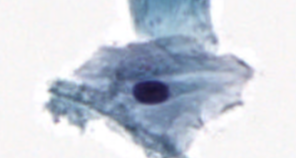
Gynecologic cytology (Pap test).
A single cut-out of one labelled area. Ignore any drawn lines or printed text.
Finding: superficial squamous cell(s)
Category: normal cellular component